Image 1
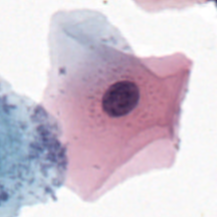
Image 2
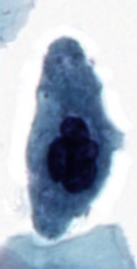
Cervical Pap test under the microscope.
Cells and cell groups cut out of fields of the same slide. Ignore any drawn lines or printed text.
Image 1: keratotic change
Image 2: high-grade squamous intraepithelial lesion (HSIL)